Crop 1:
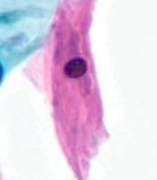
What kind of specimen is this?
Gynecologic cytology (Pap test).
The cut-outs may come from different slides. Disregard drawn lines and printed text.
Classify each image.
Superficial squamous cell(s). Category: normal cellular component.
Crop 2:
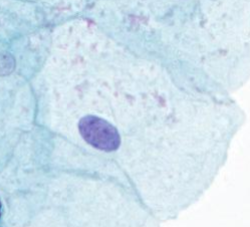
Read as intermediate squamous cell(s).
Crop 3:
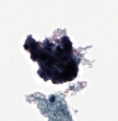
High-grade squamous intraepithelial lesion (HSIL). Category: epithelial cell abnormality, squamous.
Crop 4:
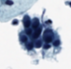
Endocervical glandular cell(s).